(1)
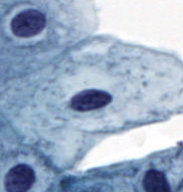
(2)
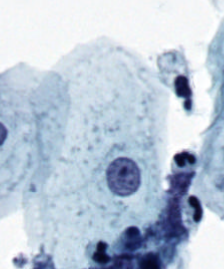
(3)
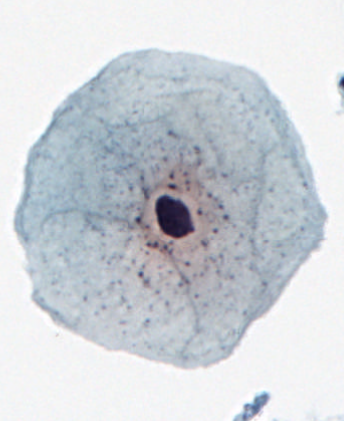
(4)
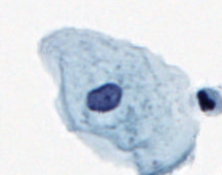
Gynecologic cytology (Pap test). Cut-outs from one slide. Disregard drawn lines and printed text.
Image 1: intermediate squamous cell(s)
Image 2: intermediate squamous cell(s)
Image 3: superficial squamous cell(s)
Image 4: intermediate squamous cell(s)